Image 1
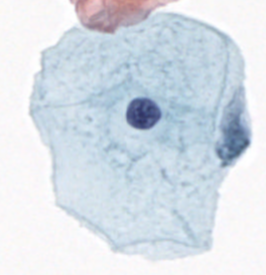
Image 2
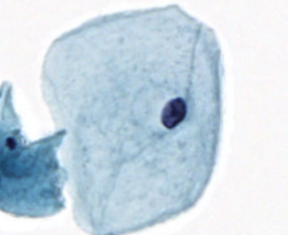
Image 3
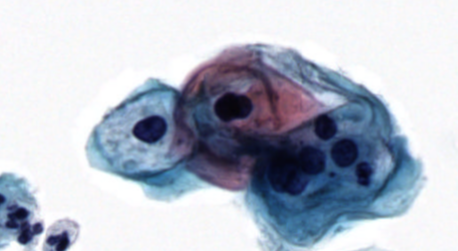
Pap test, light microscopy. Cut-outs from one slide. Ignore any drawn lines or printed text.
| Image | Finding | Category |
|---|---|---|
| 1 | intermediate squamous cell(s) | normal cellular component |
| 2 | intermediate squamous cell(s) | normal cellular component |
| 3 | LSIL | epithelial cell abnormality, squamous |